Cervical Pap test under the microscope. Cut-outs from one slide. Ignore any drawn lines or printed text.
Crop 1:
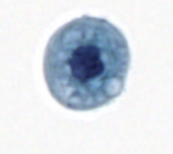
Finding: histiocyte(s)
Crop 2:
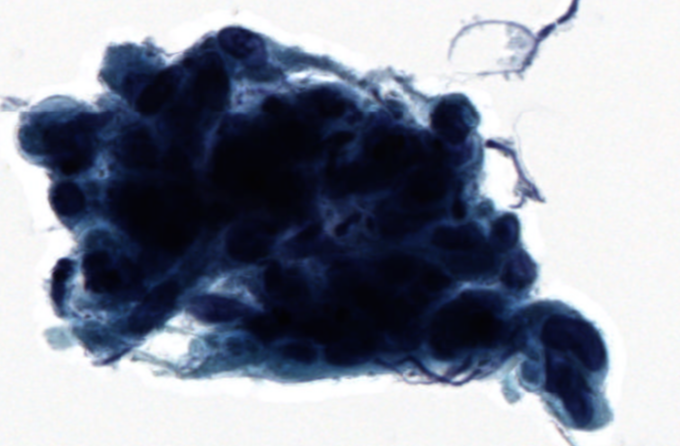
Finding: high-grade squamous intraepithelial lesion (HSIL)
Category: epithelial cell abnormality, squamous